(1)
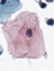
Pap test, light microscopy.
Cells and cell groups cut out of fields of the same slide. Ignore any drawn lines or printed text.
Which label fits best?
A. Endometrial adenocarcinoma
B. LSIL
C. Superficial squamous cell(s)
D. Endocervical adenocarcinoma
C. Superficial squamous cell(s)
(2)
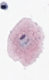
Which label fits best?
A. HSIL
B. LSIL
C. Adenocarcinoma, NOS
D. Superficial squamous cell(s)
D. Superficial squamous cell(s)
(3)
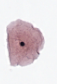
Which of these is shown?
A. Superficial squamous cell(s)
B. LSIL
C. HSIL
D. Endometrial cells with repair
A. Superficial squamous cell(s)